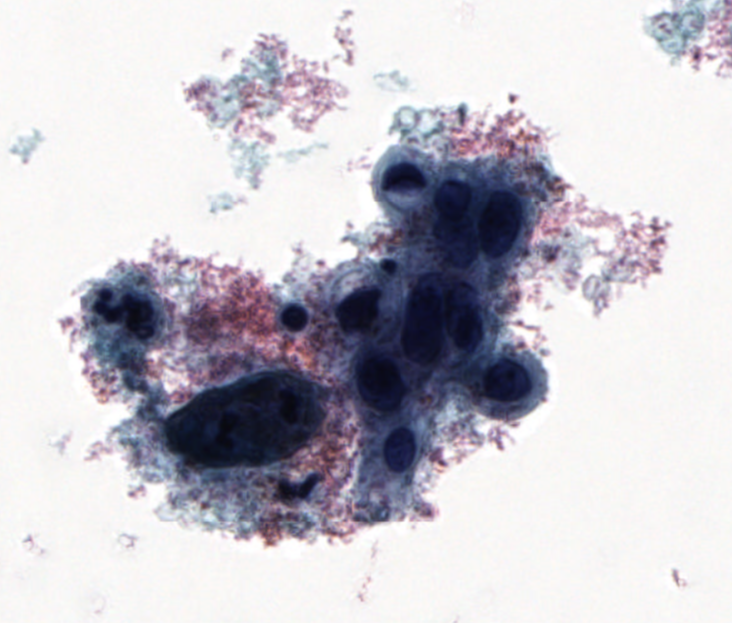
Cervical cytology, Papanicolaou stain.
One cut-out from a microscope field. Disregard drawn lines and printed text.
{"finding": "squamous cell carcinoma", "category": "epithelial cell abnormality, squamous"}